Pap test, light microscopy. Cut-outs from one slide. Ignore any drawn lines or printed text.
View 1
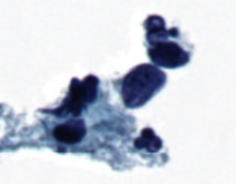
Read as HSIL.
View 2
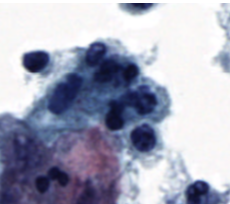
Interpretation: HSIL.
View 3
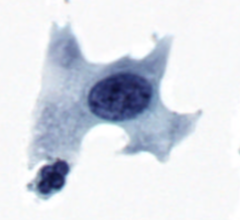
Read as LSIL.